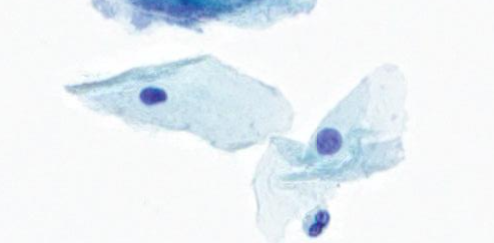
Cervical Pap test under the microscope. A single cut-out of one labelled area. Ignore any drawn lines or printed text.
Intermediate squamous cell(s). Category: normal cellular component.